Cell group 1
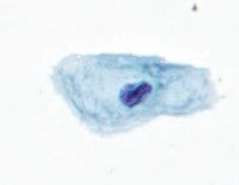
Cervical cytology, Papanicolaou stain.
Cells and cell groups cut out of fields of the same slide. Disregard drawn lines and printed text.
Finding: intermediate squamous cell(s)
Category: normal cellular component
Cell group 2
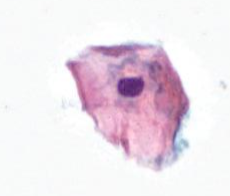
Finding: superficial squamous cell(s)
Category: normal cellular component
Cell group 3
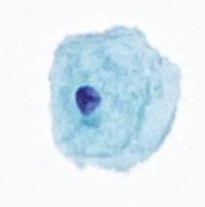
Finding: intermediate squamous cell(s)
Category: normal cellular component
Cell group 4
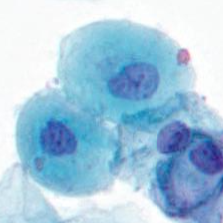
Finding: squamous metaplasia
Category: non-neoplastic finding